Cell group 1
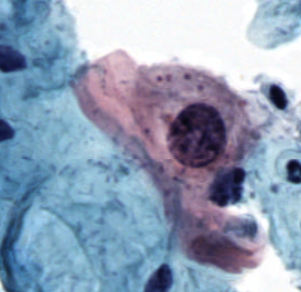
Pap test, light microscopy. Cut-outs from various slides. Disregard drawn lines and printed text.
ASC-US.
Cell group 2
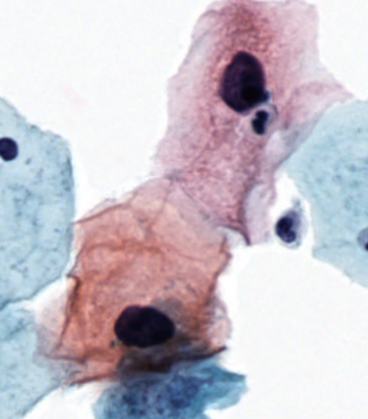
LSIL.
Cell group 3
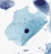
This shows intermediate squamous cell(s).
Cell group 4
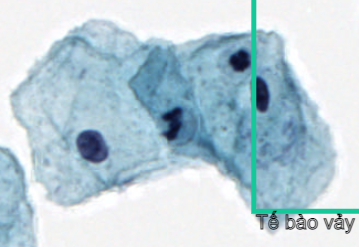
This shows intermediate squamous cell(s).
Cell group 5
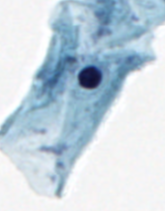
Superficial squamous cell(s).
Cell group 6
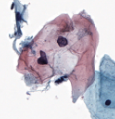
Superficial squamous cell(s).